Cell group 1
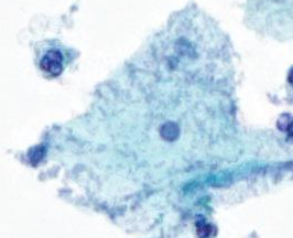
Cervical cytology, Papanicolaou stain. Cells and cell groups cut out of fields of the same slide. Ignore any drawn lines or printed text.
Shift in flora suggestive of bacterial vaginosis. Category: organism.
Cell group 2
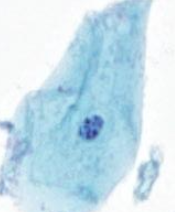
Read as superficial squamous cell(s).
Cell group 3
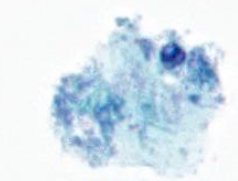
Interpretation: shift in flora suggestive of bacterial vaginosis.
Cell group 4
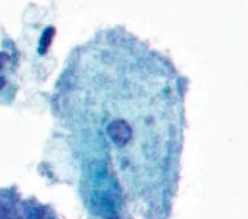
Shift in flora suggestive of bacterial vaginosis.
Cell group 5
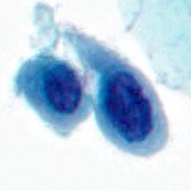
Seen here: atypical squamous cells, cannot exclude HSIL (ASC-H) (category: epithelial cell abnormality, squamous).
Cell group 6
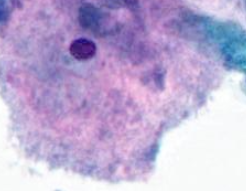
Interpretation: shift in flora suggestive of bacterial vaginosis.
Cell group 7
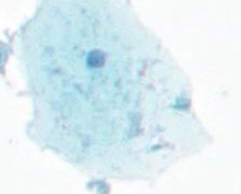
Superficial squamous cell(s).
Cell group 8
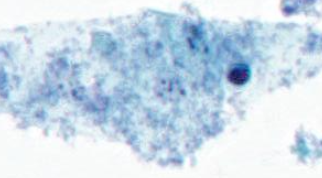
Read as shift in flora suggestive of bacterial vaginosis.